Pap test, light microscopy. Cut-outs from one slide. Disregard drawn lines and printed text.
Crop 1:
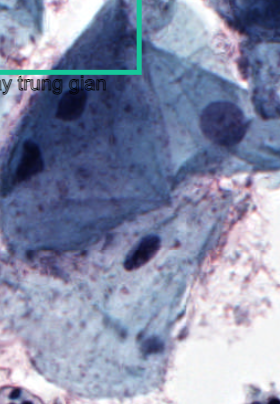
The finding here is intermediate squamous cell(s).
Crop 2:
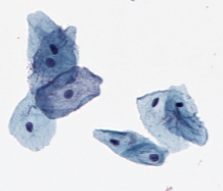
Interpretation: intermediate squamous cell(s).
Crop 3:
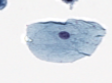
This shows intermediate squamous cell(s).
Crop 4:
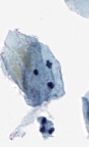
Intermediate squamous cell(s). Category: normal cellular component.
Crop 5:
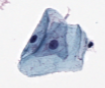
Seen here: intermediate squamous cell(s) (category: normal cellular component).